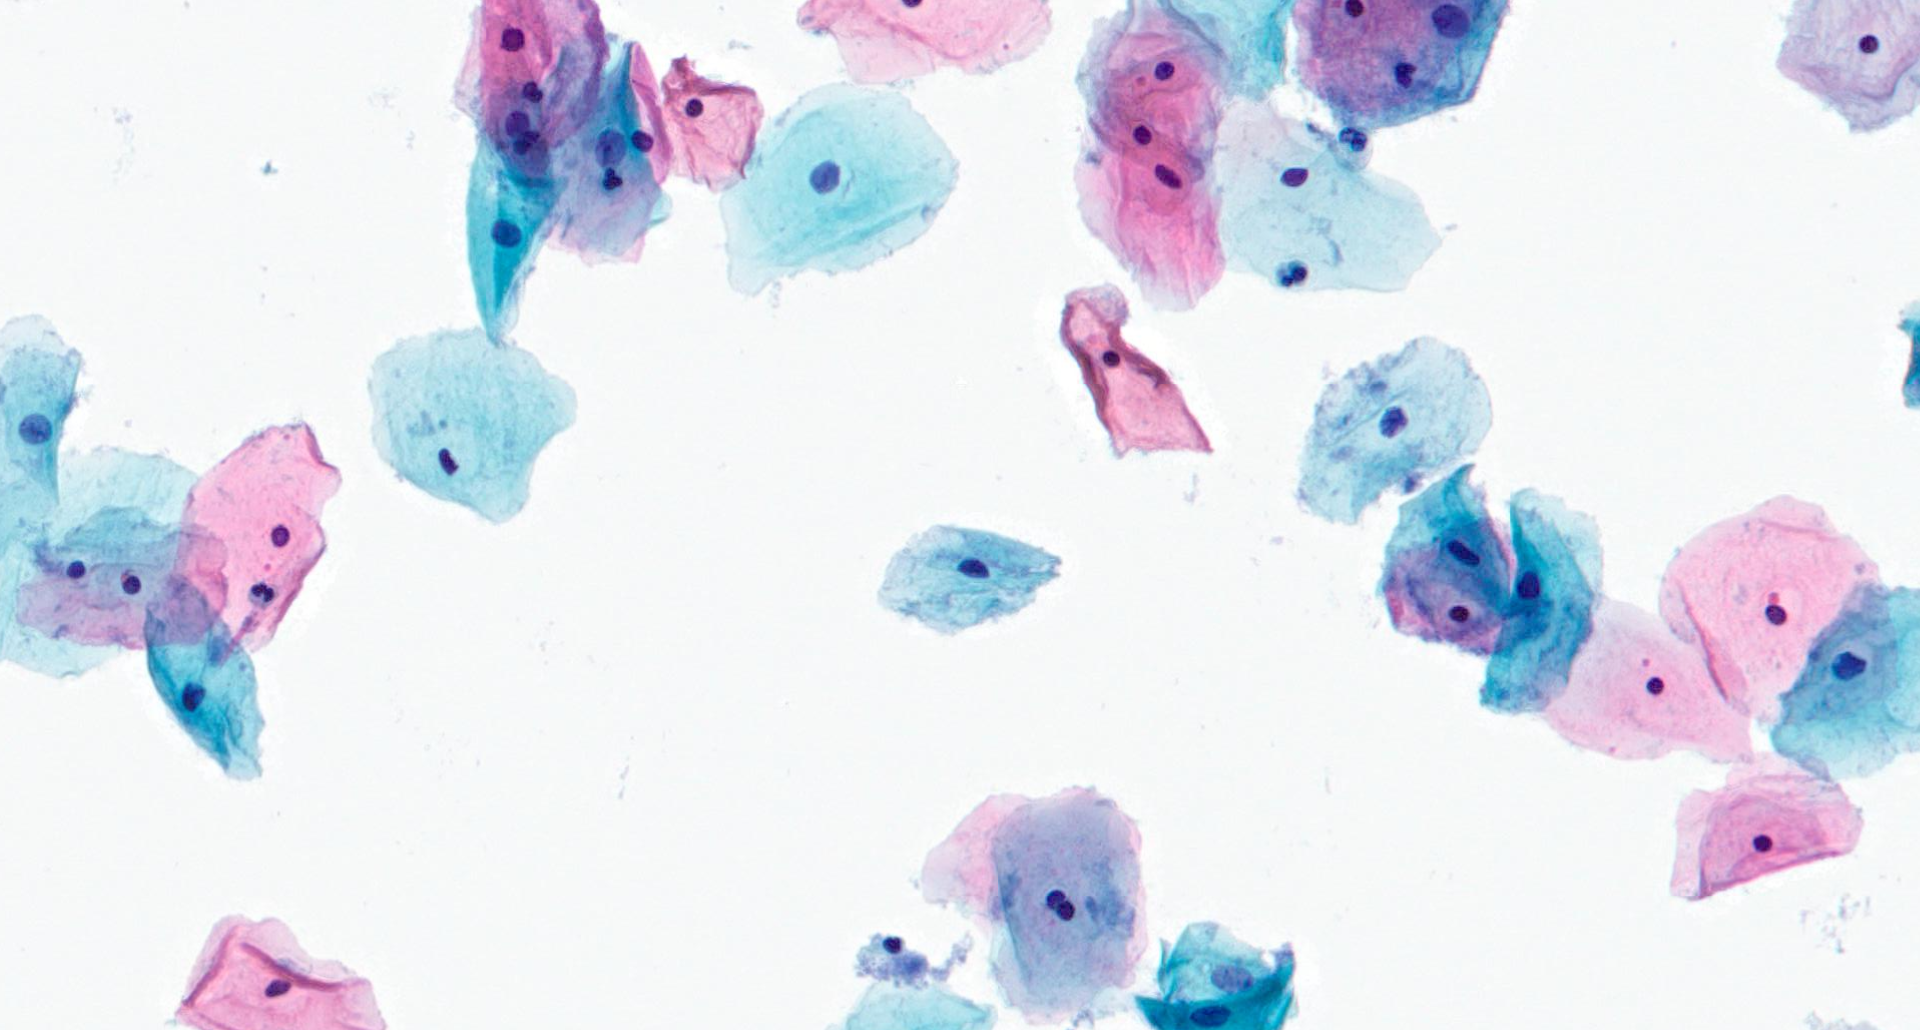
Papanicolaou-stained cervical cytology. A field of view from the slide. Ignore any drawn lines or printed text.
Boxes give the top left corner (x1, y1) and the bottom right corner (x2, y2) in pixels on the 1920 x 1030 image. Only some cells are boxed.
- x1=0, y1=412, x2=361, y2=818: superficial squamous cell(s)
- x1=343, y1=293, x2=598, y2=539: superficial squamous cell(s)
- x1=828, y1=476, x2=1099, y2=706: intermediate squamous cell(s)
- x1=884, y1=751, x2=1180, y2=1015: superficial squamous cell(s)
- x1=1286, y1=324, x2=1613, y2=778: intermediate squamous cell(s)